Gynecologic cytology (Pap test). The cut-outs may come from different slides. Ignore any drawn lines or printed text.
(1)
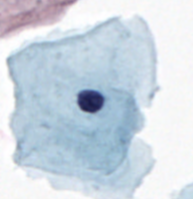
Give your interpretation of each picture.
Superficial squamous cell(s).
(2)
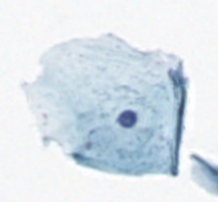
This shows superficial squamous cell(s).
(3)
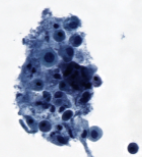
The finding here is parabasal cell(s).
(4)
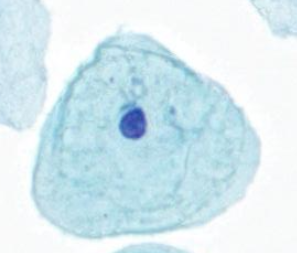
Intermediate squamous cell(s).
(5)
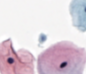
Trichomonas vaginalis. Category: organism.
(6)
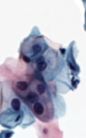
Read as LSIL.